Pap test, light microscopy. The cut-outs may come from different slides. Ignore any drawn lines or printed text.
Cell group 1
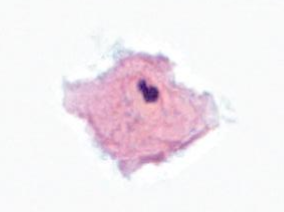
Finding: superficial squamous cell(s)
Category: normal cellular component
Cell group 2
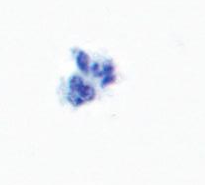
Finding: polymorphonuclear neutrophil(s)
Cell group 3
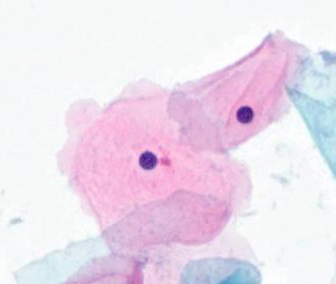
Finding: superficial squamous cell(s)
Category: normal cellular component